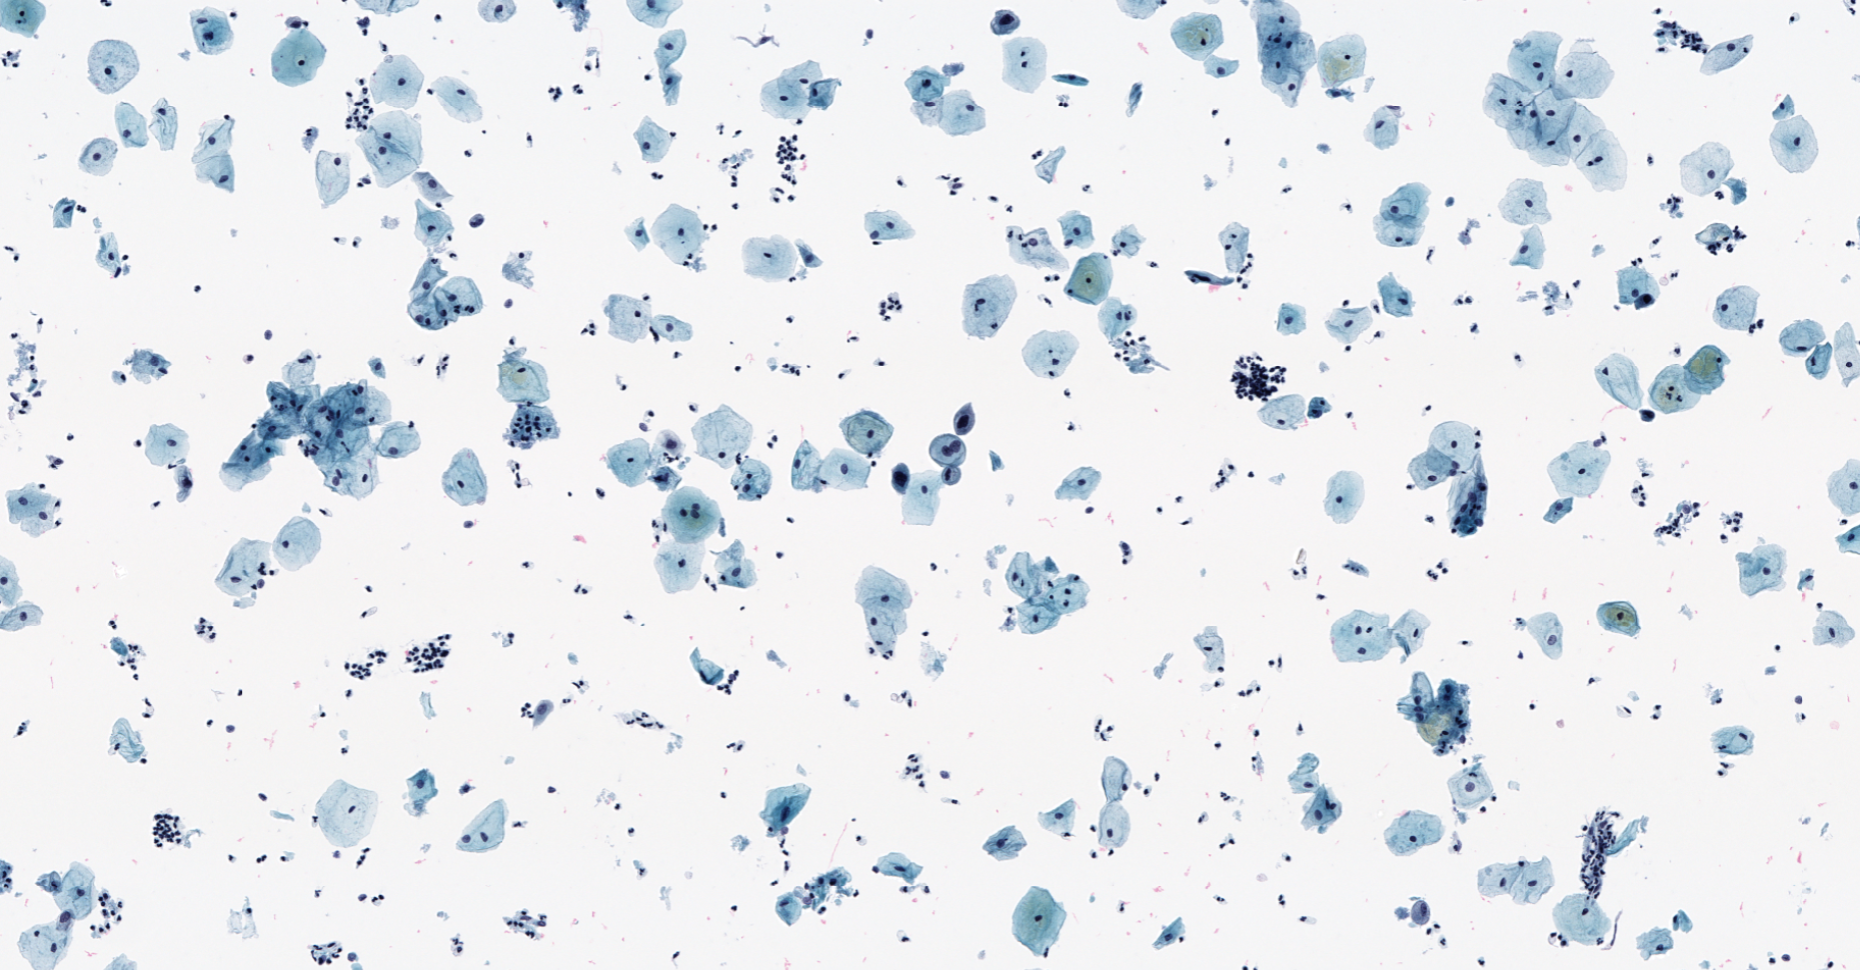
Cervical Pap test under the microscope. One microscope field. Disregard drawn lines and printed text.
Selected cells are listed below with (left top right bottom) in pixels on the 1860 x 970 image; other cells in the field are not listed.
High-grade squamous intraepithelial lesion (HSIL) at (868 451 929 501)
High-grade squamous intraepithelial lesion (HSIL) at (920 398 1008 496)